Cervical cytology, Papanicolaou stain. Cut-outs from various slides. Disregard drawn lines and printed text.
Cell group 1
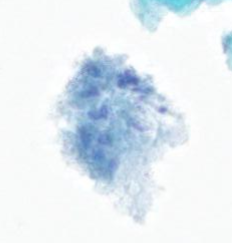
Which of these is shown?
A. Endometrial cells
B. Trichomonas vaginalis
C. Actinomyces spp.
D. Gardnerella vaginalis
B. Trichomonas vaginalis
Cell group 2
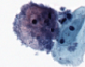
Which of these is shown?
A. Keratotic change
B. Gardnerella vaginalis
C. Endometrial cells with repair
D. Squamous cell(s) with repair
B. Gardnerella vaginalis